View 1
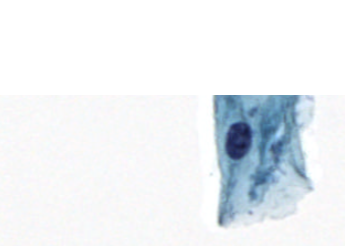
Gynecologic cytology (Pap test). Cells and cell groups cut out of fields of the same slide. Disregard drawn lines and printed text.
The finding here is intermediate squamous cell(s).
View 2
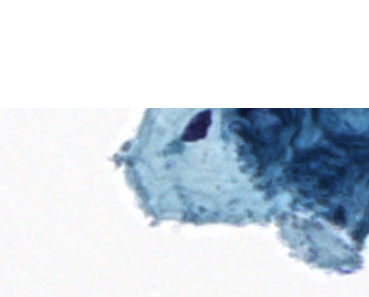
Seen here: superficial squamous cell(s) (category: normal cellular component).
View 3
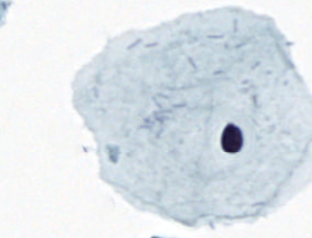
Superficial squamous cell(s).
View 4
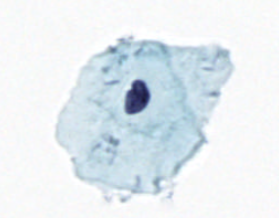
Interpretation: intermediate squamous cell(s).
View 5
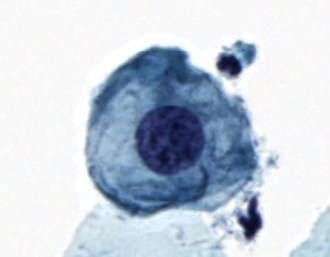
Low-grade squamous intraepithelial lesion (LSIL). Category: epithelial cell abnormality, squamous.
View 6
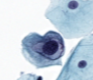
Low-grade squamous intraepithelial lesion (LSIL).